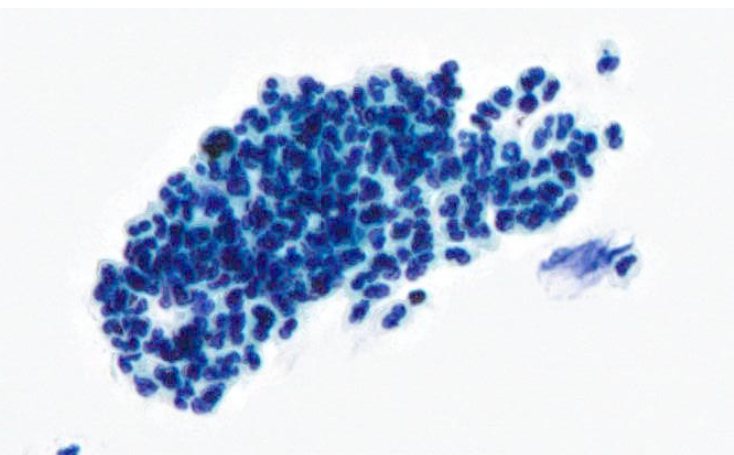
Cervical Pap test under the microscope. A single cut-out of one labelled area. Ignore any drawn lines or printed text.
Polymorphonuclear neutrophil(s).